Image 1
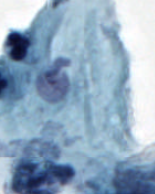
Cervical cytology, Papanicolaou stain.
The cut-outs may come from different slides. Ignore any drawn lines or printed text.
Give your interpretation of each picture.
Interpretation: intermediate squamous cell(s).
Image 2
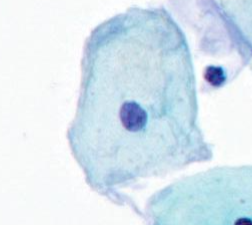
Intermediate squamous cell(s).
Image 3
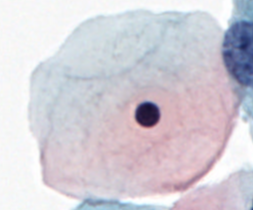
Read as superficial squamous cell(s).
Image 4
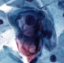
Read as LSIL.
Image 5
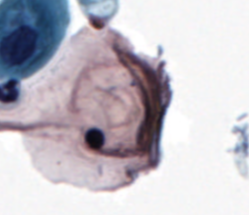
Superficial squamous cell(s). Category: normal cellular component.
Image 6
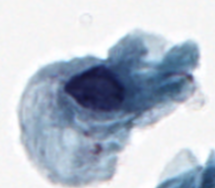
Read as atypical squamous cells of undetermined significance (ASC-US).
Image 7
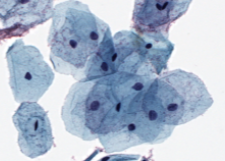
Read as intermediate squamous cell(s).
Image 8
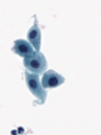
Parabasal cell(s).